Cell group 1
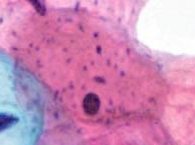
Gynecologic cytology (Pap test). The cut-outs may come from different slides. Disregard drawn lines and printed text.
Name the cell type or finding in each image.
Superficial squamous cell(s). Category: normal cellular component.
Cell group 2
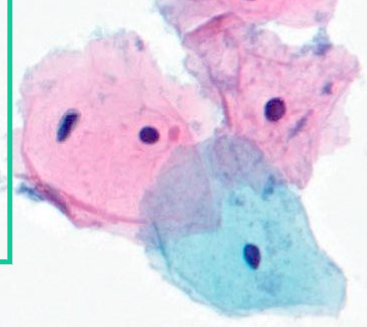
Interpretation: superficial squamous cell(s).
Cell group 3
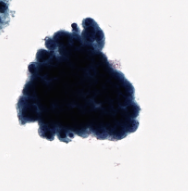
Adenocarcinoma, not otherwise specified. Category: epithelial cell abnormality, glandular.